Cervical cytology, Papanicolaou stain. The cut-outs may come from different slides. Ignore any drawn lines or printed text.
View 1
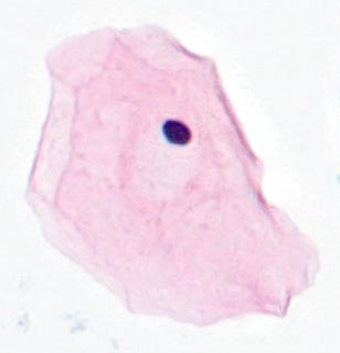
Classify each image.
Superficial squamous cell(s).
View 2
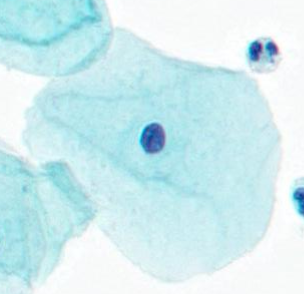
Interpretation: intermediate squamous cell(s).
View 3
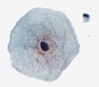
Superficial squamous cell(s). Category: normal cellular component.